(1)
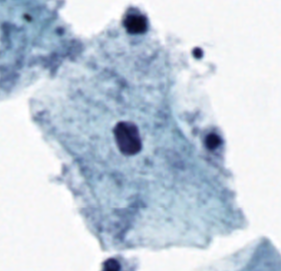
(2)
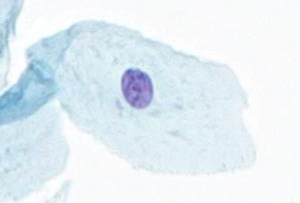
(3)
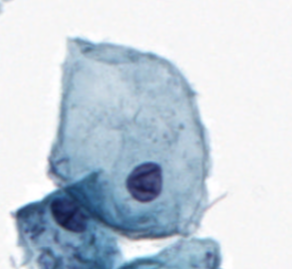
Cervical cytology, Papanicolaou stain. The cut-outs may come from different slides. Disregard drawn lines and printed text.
Image 1: superficial squamous cell(s)
Image 2: intermediate squamous cell(s)
Image 3: intermediate squamous cell(s)